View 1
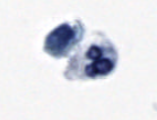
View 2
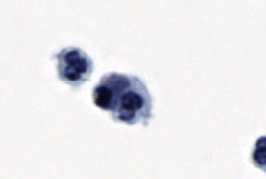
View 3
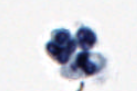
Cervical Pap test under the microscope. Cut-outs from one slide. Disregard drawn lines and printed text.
{"view_1": "neutrophil(s)", "view_2": "neutrophil(s)", "view_3": "neutrophil(s)"}